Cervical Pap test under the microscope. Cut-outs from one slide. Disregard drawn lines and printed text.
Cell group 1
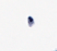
The finding here is polymorphonuclear neutrophil(s).
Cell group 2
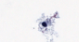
Read as polymorphonuclear neutrophil(s).
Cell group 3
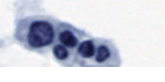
Read as polymorphonuclear neutrophil(s).
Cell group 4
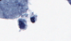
The finding here is polymorphonuclear neutrophil(s).
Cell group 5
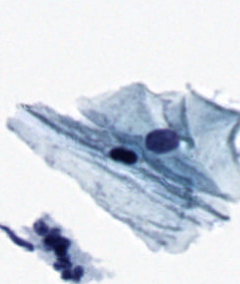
Intermediate squamous cell(s).
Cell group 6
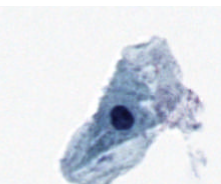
Read as intermediate squamous cell(s).
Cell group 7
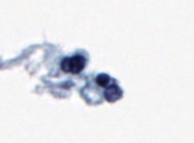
This shows polymorphonuclear neutrophil(s).
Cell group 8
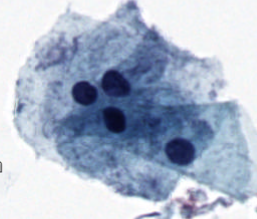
Seen here: intermediate squamous cell(s) (category: normal cellular component).